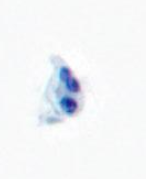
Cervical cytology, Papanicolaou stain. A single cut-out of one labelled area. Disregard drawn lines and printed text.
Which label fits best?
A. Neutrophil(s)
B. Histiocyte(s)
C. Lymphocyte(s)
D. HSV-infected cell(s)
A. Neutrophil(s)